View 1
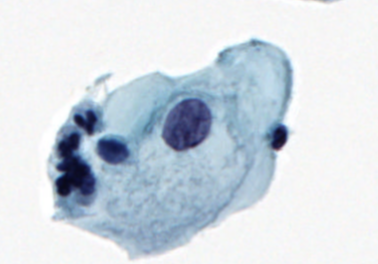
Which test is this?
Papanicolaou-stained cervical cytology.
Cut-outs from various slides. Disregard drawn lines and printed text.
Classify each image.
The finding here is ASC-US.
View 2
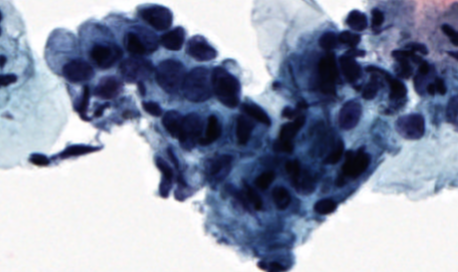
Read as endocervical glandular cell(s).
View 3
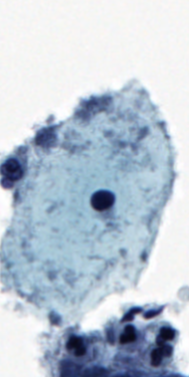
This shows superficial squamous cell(s).
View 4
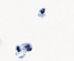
Interpretation: polymorphonuclear neutrophil(s).
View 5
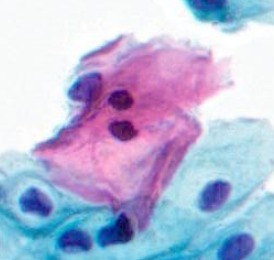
ASC-US.
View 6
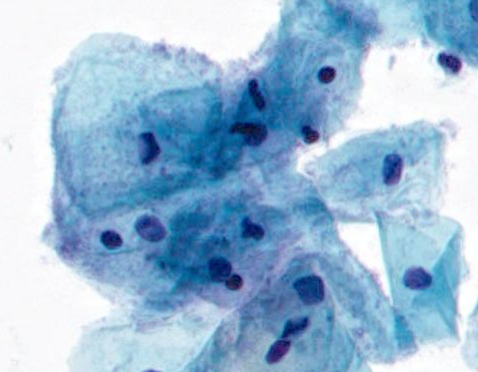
Gardnerella vaginalis. Category: organism.